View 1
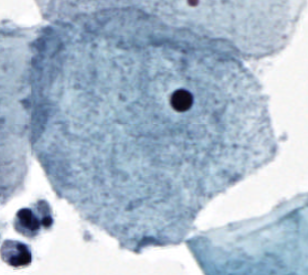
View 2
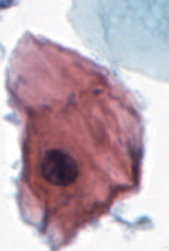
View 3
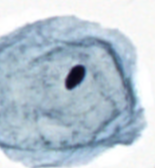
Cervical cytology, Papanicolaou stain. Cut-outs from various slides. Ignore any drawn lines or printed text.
View 1: superficial squamous cell(s)
View 2: superficial squamous cell(s)
View 3: superficial squamous cell(s)